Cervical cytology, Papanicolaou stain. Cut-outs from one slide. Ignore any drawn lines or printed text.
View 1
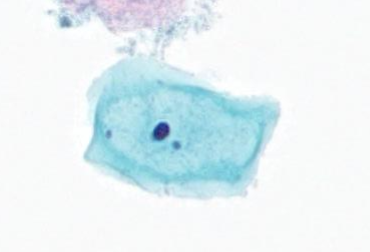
Superficial squamous cell(s). Category: normal cellular component.
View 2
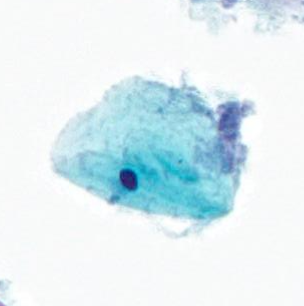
The finding here is superficial squamous cell(s).
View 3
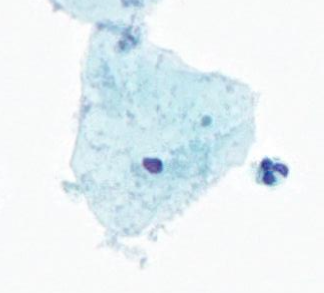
Read as superficial squamous cell(s).
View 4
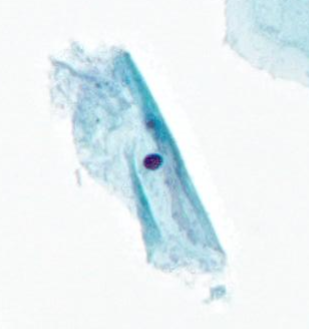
Seen here: superficial squamous cell(s) (category: normal cellular component).
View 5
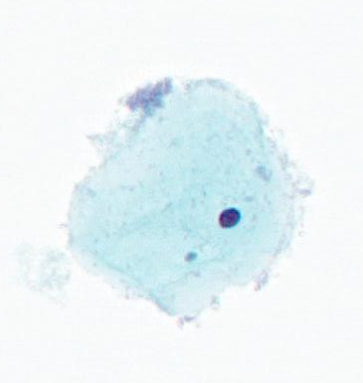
Read as superficial squamous cell(s).